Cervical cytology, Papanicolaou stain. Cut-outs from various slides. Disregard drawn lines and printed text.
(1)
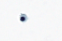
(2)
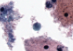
Image 1: polymorphonuclear neutrophil(s)
Image 2: Trichomonas vaginalis